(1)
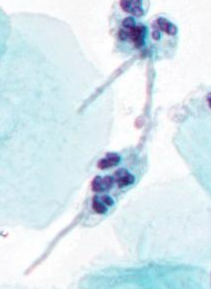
Gynecologic cytology (Pap test).
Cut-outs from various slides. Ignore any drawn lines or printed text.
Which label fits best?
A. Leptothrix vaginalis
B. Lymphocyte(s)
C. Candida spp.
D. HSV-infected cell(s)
C. Candida spp.
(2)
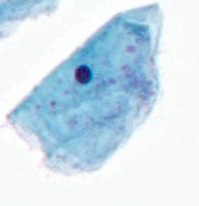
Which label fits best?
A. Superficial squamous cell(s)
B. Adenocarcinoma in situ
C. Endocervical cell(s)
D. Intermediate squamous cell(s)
A. Superficial squamous cell(s)
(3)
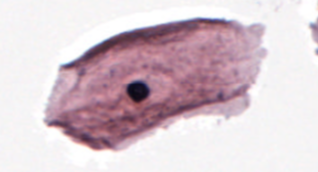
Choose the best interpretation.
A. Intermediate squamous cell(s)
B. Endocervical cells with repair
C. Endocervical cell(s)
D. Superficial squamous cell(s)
D. Superficial squamous cell(s)